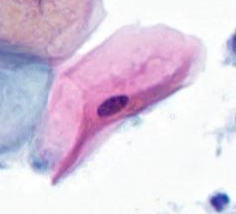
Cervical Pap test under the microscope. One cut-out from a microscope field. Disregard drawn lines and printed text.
{"finding": "superficial squamous cell(s)", "category": "normal cellular component"}